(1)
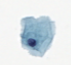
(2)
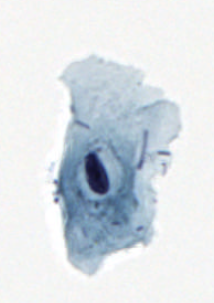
Cervical cytology, Papanicolaou stain.
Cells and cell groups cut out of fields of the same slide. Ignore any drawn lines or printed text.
{"image_1": "intermediate squamous cell(s)", "image_2": "intermediate squamous cell(s)"}